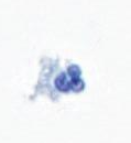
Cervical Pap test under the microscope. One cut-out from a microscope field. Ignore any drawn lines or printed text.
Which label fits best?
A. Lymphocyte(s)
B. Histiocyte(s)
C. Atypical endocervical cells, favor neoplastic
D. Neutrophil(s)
D. Neutrophil(s)